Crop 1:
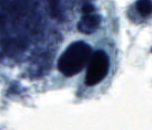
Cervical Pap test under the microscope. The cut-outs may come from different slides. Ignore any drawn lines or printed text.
Finding: high-grade squamous intraepithelial lesion (HSIL)
Category: epithelial cell abnormality, squamous
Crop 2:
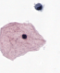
Finding: superficial squamous cell(s)
Category: normal cellular component
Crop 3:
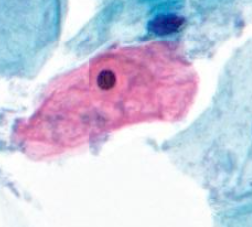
Finding: superficial squamous cell(s)
Category: normal cellular component
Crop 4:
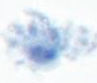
Finding: Trichomonas vaginalis
Category: organism